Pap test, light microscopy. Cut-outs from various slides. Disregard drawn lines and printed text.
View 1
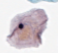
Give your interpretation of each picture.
Read as superficial squamous cell(s).
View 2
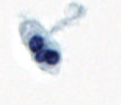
The finding here is neutrophil(s).
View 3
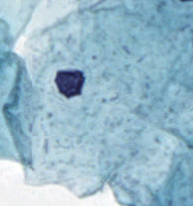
Intermediate squamous cell(s). Category: normal cellular component.